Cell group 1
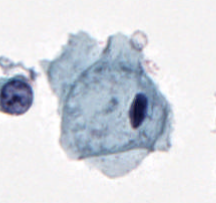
Cervical cytology, Papanicolaou stain.
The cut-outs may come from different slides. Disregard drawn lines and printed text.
Read as squamous cell(s) with repair.
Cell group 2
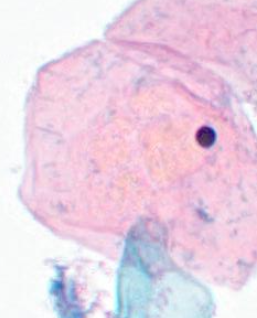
This shows superficial squamous cell(s).
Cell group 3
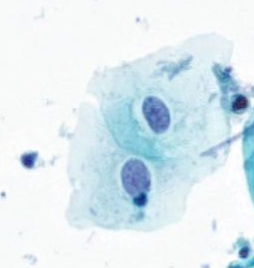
Seen here: intermediate squamous cell(s) (category: normal cellular component).